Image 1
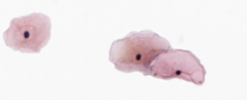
Pap test, light microscopy.
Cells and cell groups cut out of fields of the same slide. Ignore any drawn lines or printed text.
This shows superficial squamous cell(s).
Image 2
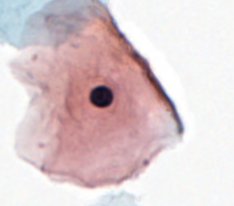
Seen here: superficial squamous cell(s) (category: normal cellular component).
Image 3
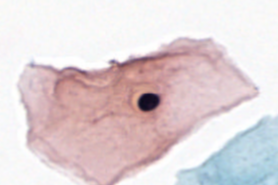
Interpretation: superficial squamous cell(s).
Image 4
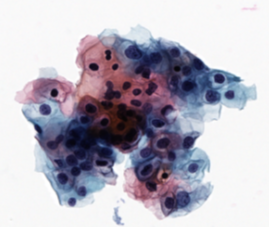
LSIL.
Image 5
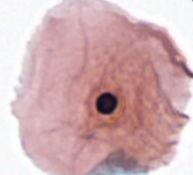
Superficial squamous cell(s).
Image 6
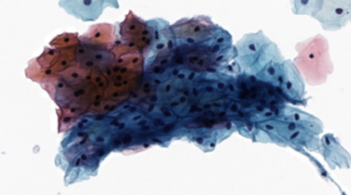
Interpretation: ASC-US.